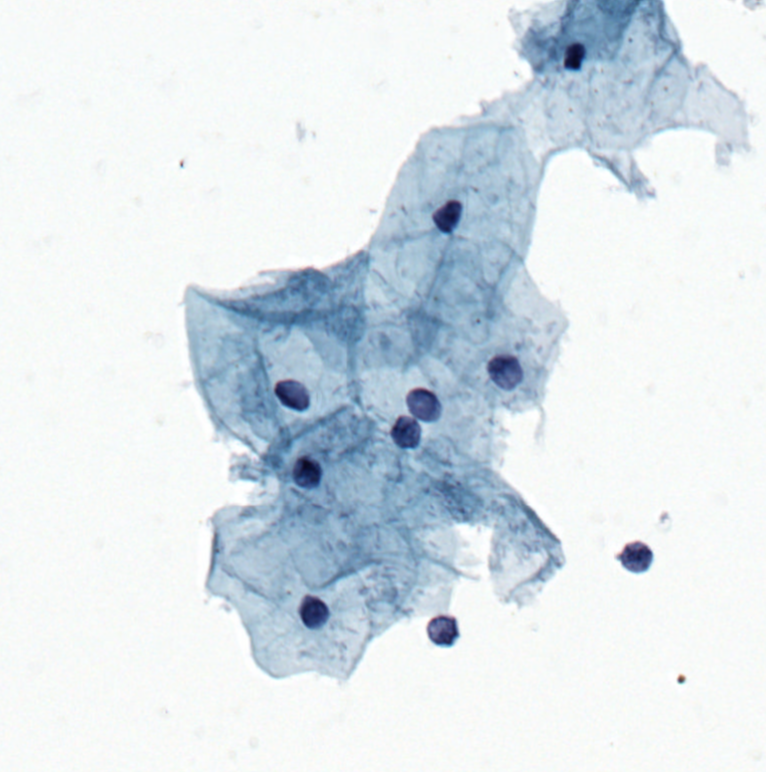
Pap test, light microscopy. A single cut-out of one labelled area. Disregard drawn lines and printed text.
Interpretation: Gardnerella vaginalis (shift in flora suggestive of bacterial vaginosis).